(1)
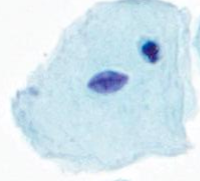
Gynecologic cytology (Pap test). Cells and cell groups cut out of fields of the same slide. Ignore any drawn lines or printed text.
Interpretation: intermediate squamous cell(s).
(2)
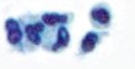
This shows neutrophil(s).
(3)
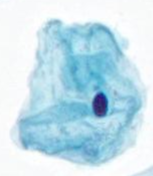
Interpretation: superficial squamous cell(s).
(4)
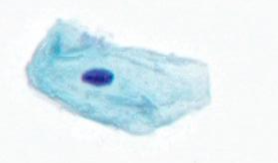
Intermediate squamous cell(s). Category: normal cellular component.
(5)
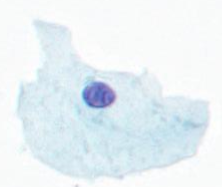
Interpretation: intermediate squamous cell(s).